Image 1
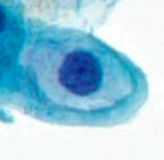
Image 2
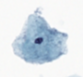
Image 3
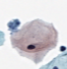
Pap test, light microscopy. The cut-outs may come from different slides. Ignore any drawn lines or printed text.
Image 1: LSIL
Image 2: intermediate squamous cell(s)
Image 3: superficial squamous cell(s)